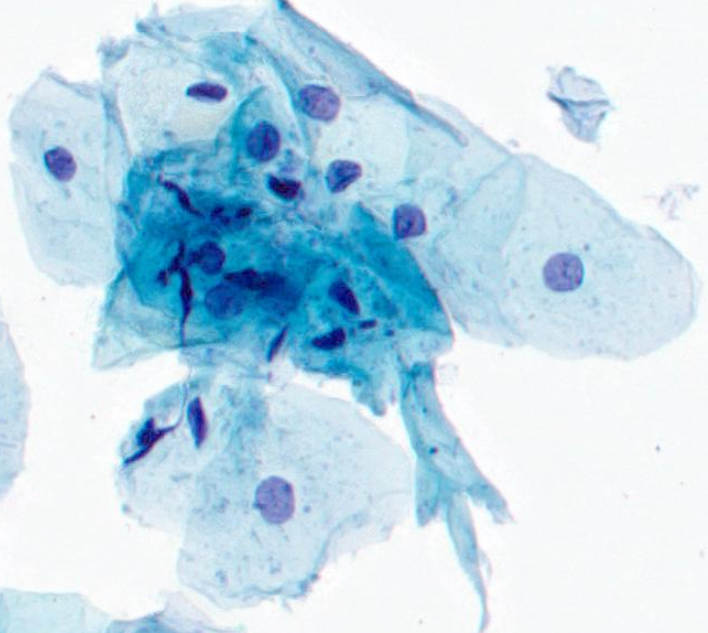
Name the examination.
Pap test, light microscopy.
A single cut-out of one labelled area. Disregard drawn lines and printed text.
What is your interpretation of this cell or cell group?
Intermediate squamous cell(s).